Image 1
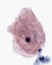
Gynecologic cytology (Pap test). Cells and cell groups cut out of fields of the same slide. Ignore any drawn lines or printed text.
Finding: superficial squamous cell(s)
Category: normal cellular component
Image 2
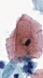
Finding: superficial squamous cell(s)
Category: normal cellular component
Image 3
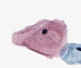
Finding: superficial squamous cell(s)
Category: normal cellular component
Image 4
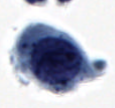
Finding: HSIL
Category: epithelial cell abnormality, squamous
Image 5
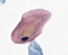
Finding: superficial squamous cell(s)
Category: normal cellular component